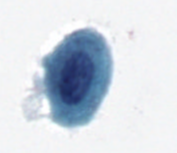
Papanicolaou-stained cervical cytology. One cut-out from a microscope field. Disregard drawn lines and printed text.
Finding: squamous metaplasia
Category: non-neoplastic finding